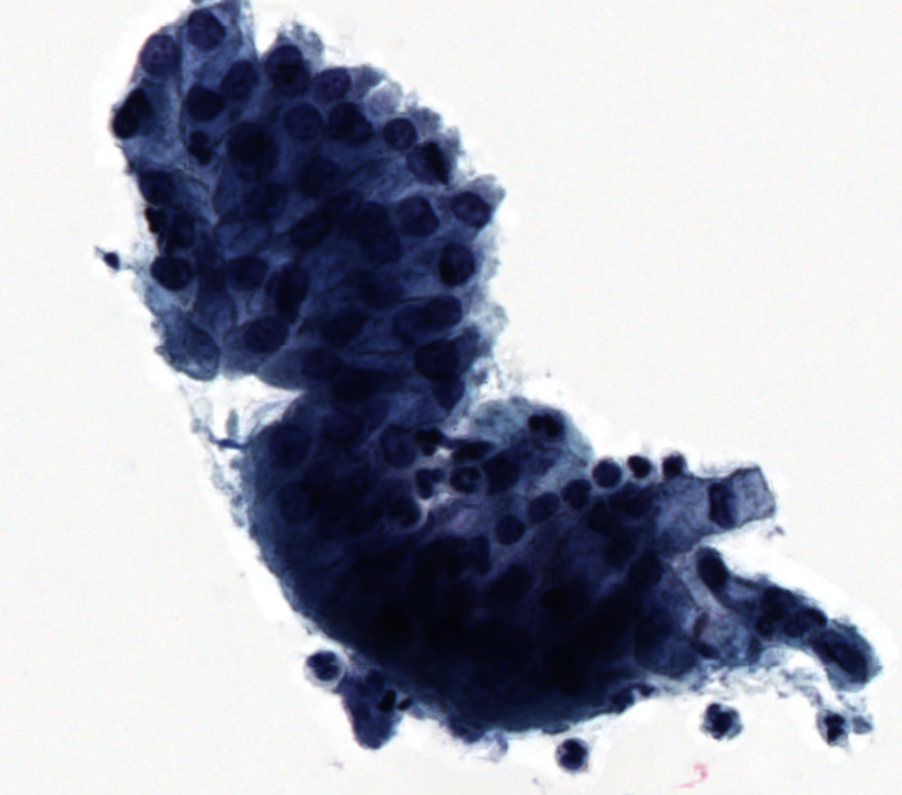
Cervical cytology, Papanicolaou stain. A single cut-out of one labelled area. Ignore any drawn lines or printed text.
Finding: endocervical cell(s)
Category: normal cellular component